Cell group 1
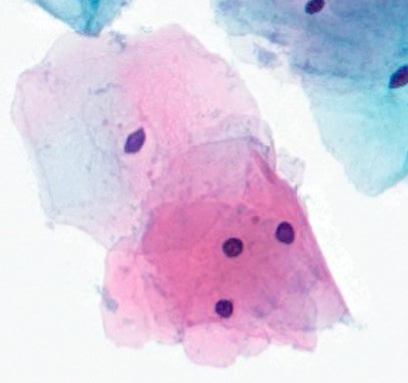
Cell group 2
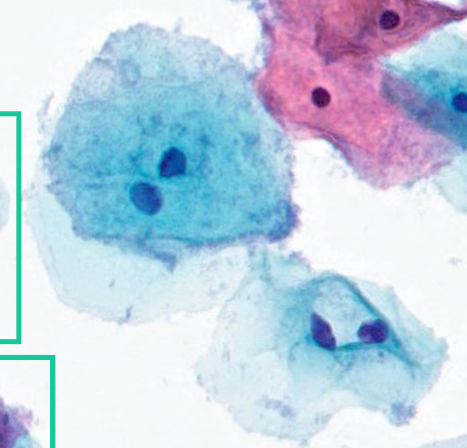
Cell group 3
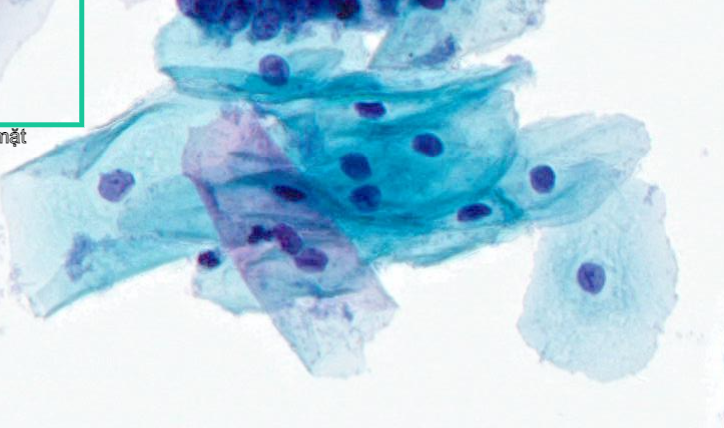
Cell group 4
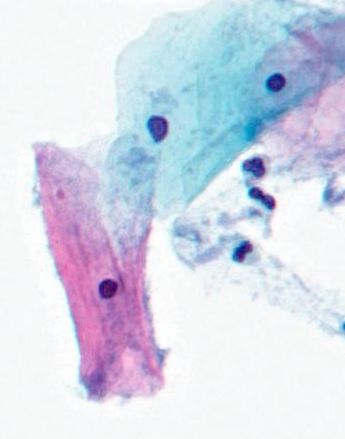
Gynecologic cytology (Pap test).
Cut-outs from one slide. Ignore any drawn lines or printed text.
{"cell_group_1": "superficial squamous cell(s)", "cell_group_2": "superficial squamous cell(s)", "cell_group_3": "intermediate squamous cell(s)", "cell_group_4": "superficial squamous cell(s)"}